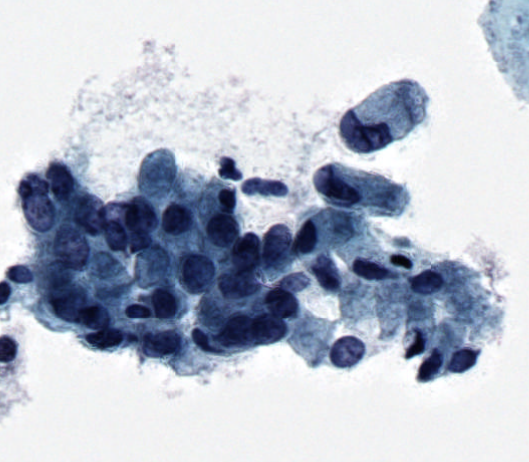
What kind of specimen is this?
Cervical Pap test under the microscope.
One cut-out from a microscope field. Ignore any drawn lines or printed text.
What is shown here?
Endocervical cell(s).